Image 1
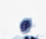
Papanicolaou-stained cervical cytology.
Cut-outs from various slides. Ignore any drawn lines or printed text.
Seen here: atypical squamous cells, cannot exclude HSIL (ASC-H) (category: epithelial cell abnormality, squamous).
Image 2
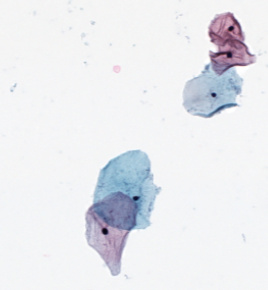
Interpretation: superficial squamous cell(s).